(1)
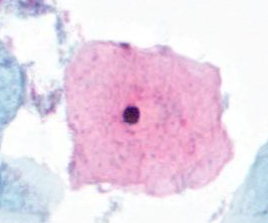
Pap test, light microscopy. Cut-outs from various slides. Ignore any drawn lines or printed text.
Seen here: superficial squamous cell(s) (category: normal cellular component).
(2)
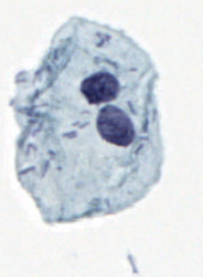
Read as intermediate squamous cell(s).
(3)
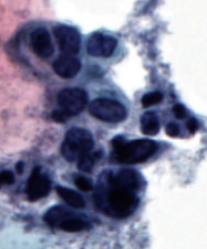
Read as high-grade squamous intraepithelial lesion (HSIL).
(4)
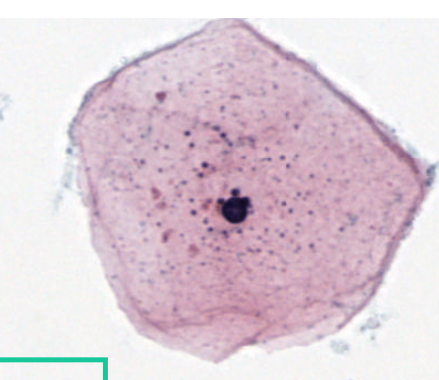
Superficial squamous cell(s). Category: normal cellular component.
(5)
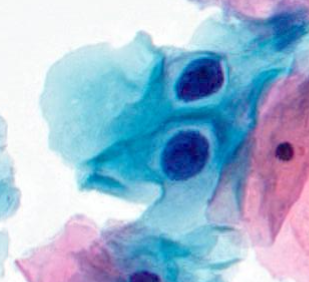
Low-grade squamous intraepithelial lesion (LSIL).
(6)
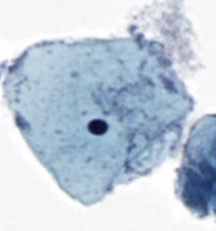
The finding here is superficial squamous cell(s).